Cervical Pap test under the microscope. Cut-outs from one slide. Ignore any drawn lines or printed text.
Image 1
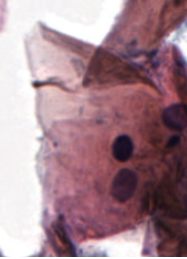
Superficial squamous cell(s).
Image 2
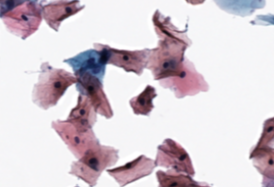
Fungal organisms morphologically consistent with Candida spp.
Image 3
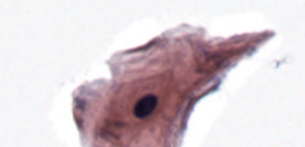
Interpretation: superficial squamous cell(s).
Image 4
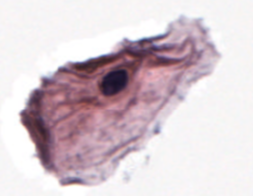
This shows superficial squamous cell(s).